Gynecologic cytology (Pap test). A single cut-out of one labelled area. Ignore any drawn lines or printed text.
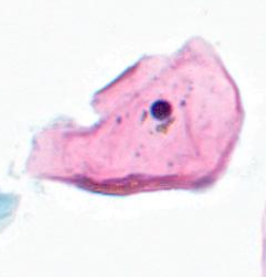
Interpretation: superficial squamous cell(s).